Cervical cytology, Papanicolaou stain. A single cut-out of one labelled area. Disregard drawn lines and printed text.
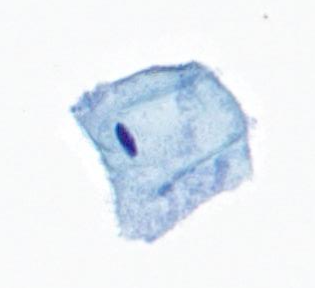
Finding: superficial squamous cell(s)
Category: normal cellular component